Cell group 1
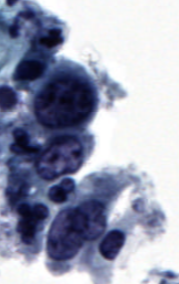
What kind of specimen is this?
Papanicolaou-stained cervical cytology.
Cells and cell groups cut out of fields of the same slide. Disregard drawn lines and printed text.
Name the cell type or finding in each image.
The finding here is HSIL.
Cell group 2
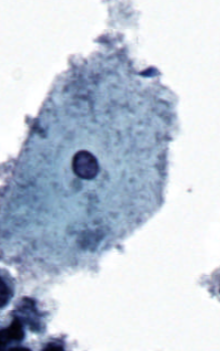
This shows intermediate squamous cell(s).
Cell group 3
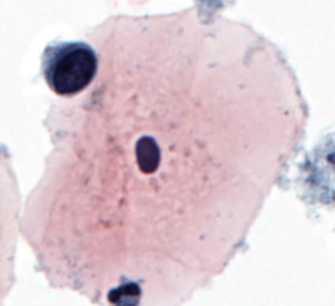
Interpretation: superficial squamous cell(s).
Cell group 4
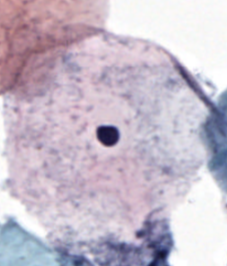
Seen here: superficial squamous cell(s) (category: normal cellular component).